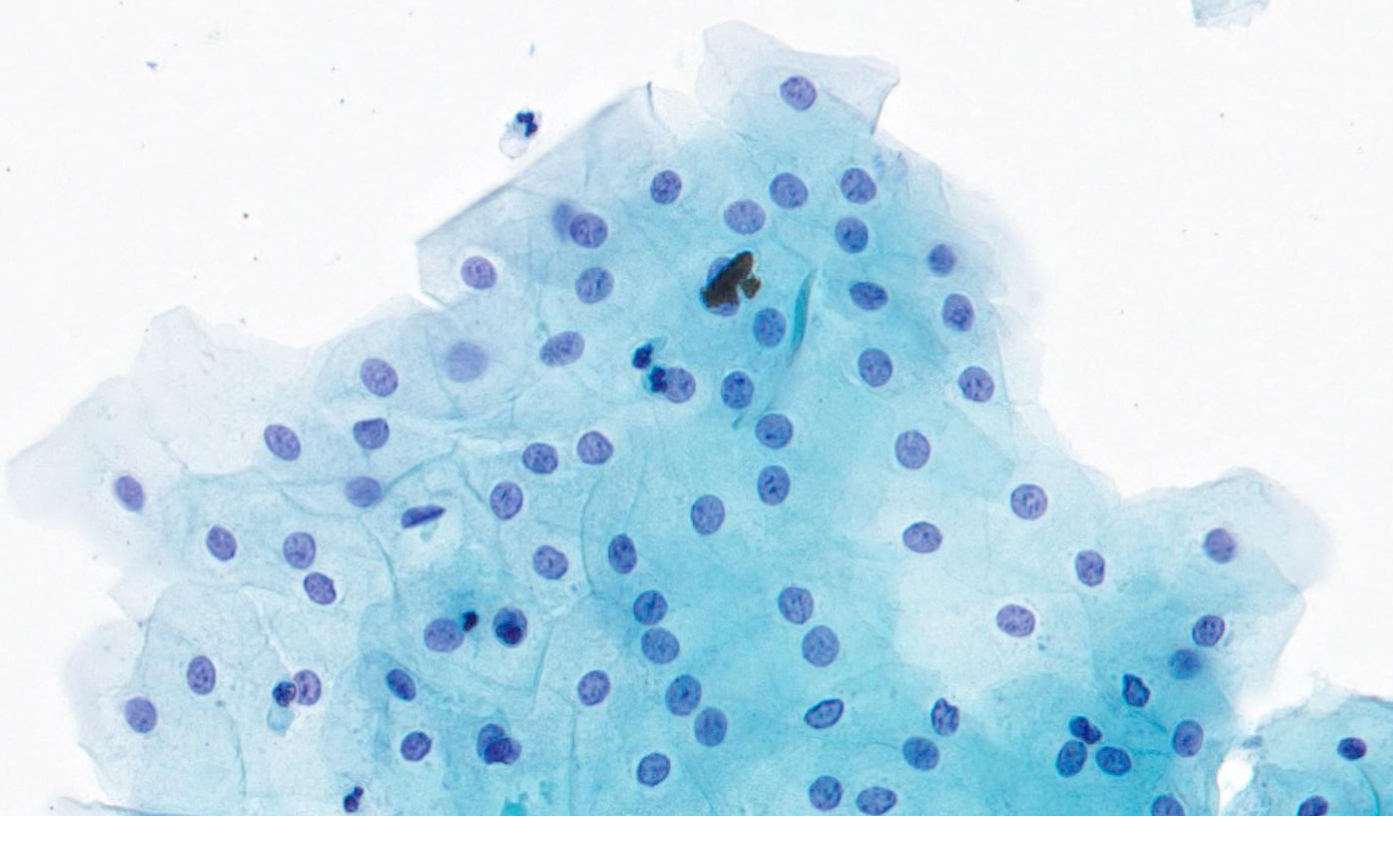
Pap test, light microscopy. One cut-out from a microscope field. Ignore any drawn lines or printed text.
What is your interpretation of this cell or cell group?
Read as intermediate squamous cell(s).